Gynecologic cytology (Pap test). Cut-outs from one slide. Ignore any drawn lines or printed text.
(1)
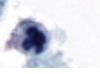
{"finding": "superficial squamous cell(s)", "category": "normal cellular component"}
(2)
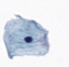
{"finding": "superficial squamous cell(s)", "category": "normal cellular component"}
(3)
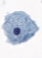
{"finding": "intermediate squamous cell(s)", "category": "normal cellular component"}
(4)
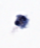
{"finding": "neutrophil(s)"}
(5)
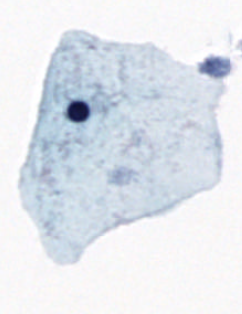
{"finding": "superficial squamous cell(s)", "category": "normal cellular component"}